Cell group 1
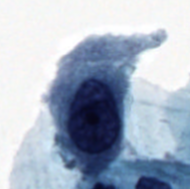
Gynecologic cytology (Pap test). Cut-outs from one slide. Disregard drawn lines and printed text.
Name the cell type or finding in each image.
Read as ASC-US.
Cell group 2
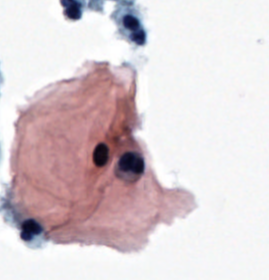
Superficial squamous cell(s).
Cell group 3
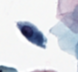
Read as atypical glandular cells, favor neoplastic (AGC-FN).
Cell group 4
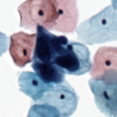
Seen here: adenocarcinoma in situ (category: epithelial cell abnormality, glandular).
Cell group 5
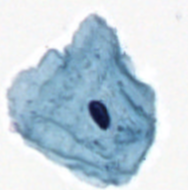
Intermediate squamous cell(s).
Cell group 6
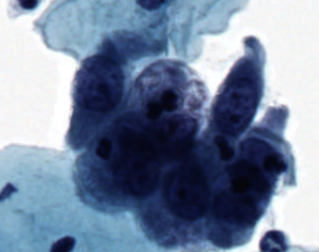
Atypical glandular cells, favor neoplastic (AGC-FN). Category: epithelial cell abnormality, glandular.